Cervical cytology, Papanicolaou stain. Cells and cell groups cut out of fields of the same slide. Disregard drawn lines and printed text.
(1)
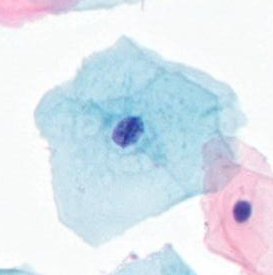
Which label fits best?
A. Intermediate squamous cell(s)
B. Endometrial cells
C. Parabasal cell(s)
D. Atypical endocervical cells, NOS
A. Intermediate squamous cell(s)
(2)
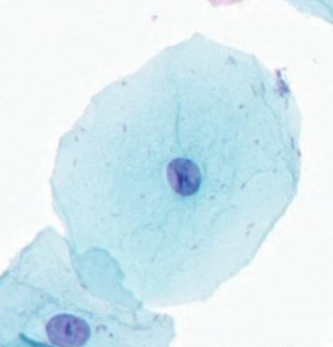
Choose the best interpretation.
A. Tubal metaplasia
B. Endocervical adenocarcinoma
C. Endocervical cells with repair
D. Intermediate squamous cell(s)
D. Intermediate squamous cell(s)